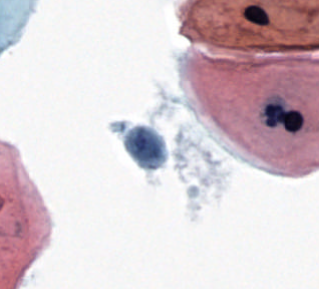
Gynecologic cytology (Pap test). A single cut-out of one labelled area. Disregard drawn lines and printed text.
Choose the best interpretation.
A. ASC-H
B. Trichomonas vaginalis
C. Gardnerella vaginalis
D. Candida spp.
B. Trichomonas vaginalis